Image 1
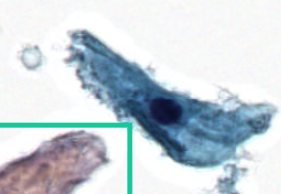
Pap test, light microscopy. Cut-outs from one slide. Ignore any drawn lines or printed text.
Finding: intermediate squamous cell(s)
Category: normal cellular component
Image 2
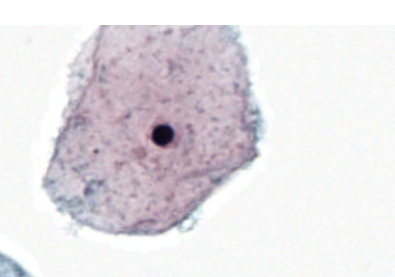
Finding: superficial squamous cell(s)
Category: normal cellular component
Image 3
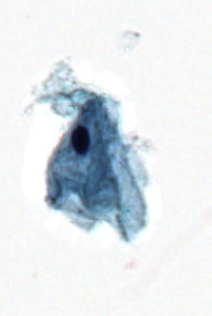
Finding: intermediate squamous cell(s)
Category: normal cellular component
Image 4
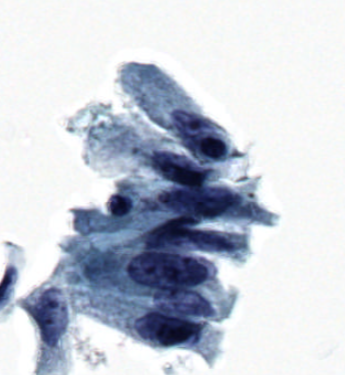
Finding: atypical endocervical cells, favor neoplastic
Category: epithelial cell abnormality, glandular